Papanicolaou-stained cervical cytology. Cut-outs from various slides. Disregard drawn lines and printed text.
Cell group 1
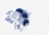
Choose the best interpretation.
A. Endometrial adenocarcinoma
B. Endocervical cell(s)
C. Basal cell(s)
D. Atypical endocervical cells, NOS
B. Endocervical cell(s)
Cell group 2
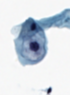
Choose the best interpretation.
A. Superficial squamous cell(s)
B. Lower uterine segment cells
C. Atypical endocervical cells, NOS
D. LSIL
D. LSIL